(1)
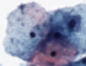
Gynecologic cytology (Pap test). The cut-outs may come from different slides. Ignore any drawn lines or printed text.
Read as Gardnerella vaginalis.
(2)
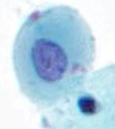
This shows squamous metaplasia.